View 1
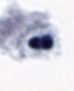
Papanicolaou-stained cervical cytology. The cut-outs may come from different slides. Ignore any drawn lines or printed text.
Finding: polymorphonuclear neutrophil(s)
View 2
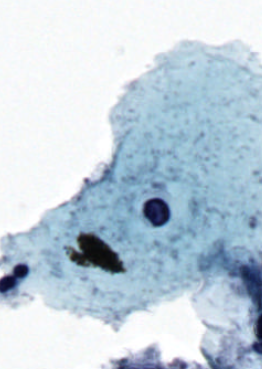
Finding: superficial squamous cell(s)
Category: normal cellular component
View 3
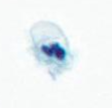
Finding: polymorphonuclear neutrophil(s)
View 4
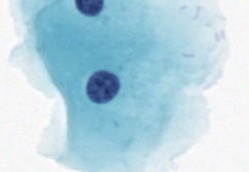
Finding: intermediate squamous cell(s)
Category: normal cellular component
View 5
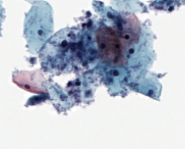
Finding: Gardnerella vaginalis
Category: organism
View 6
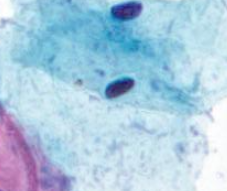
Finding: superficial squamous cell(s)
Category: normal cellular component
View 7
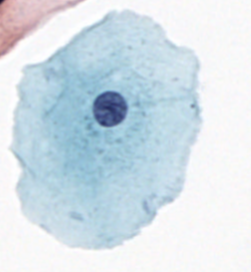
Finding: intermediate squamous cell(s)
Category: normal cellular component
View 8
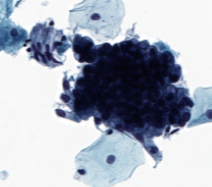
Finding: endocervical glandular cell(s)
Category: normal cellular component